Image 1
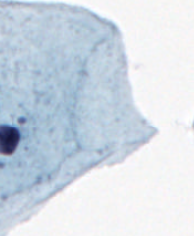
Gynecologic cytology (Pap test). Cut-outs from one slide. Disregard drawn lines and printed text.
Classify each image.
Read as superficial squamous cell(s).
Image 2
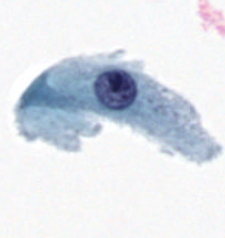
The finding here is intermediate squamous cell(s).
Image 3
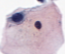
Seen here: superficial squamous cell(s) (category: normal cellular component).
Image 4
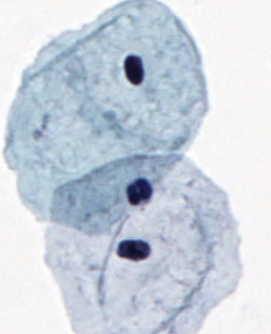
Seen here: superficial squamous cell(s) (category: normal cellular component).
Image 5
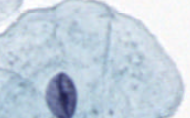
Intermediate squamous cell(s).